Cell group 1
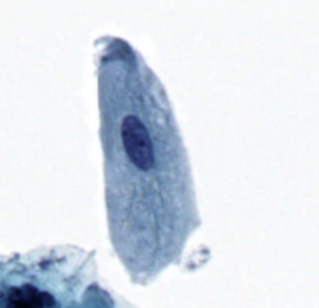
Papanicolaou-stained cervical cytology.
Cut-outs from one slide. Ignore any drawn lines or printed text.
Read as intermediate squamous cell(s).
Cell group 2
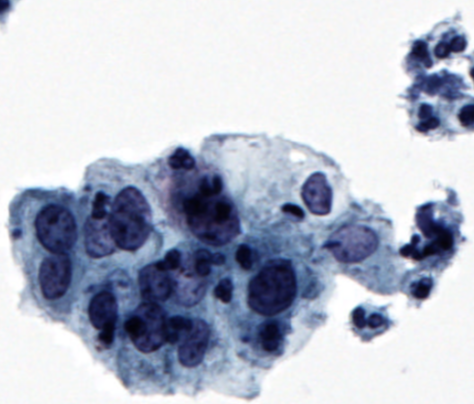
This shows ASC-H.